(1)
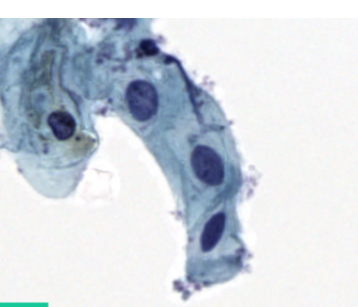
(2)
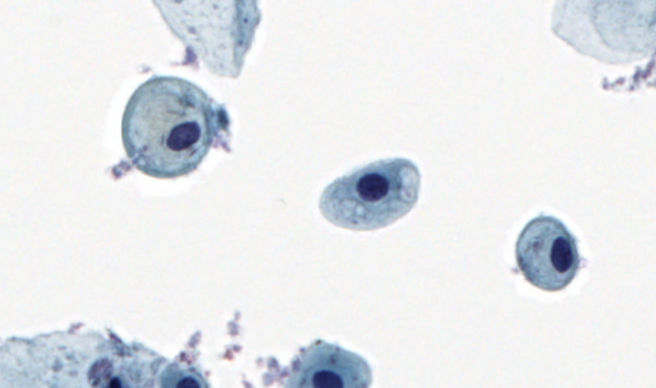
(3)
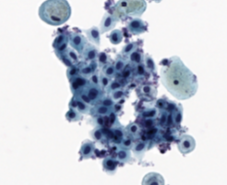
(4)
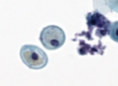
Pap test, light microscopy.
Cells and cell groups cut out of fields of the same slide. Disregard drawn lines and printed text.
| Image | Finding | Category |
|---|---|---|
| 1 | squamous metaplasia | non-neoplastic finding |
| 2 | parabasal cell(s) | normal cellular component |
| 3 | ASC-H | epithelial cell abnormality, squamous |
| 4 | parabasal cell(s) | normal cellular component |